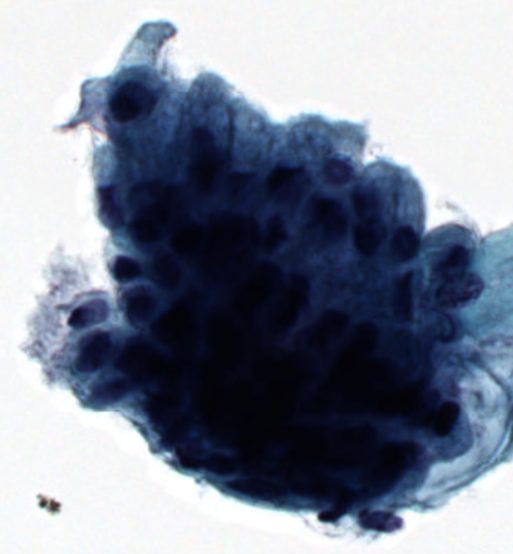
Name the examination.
Cervical Pap test under the microscope.
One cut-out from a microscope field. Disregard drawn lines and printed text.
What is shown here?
This shows endocervical glandular cell(s).